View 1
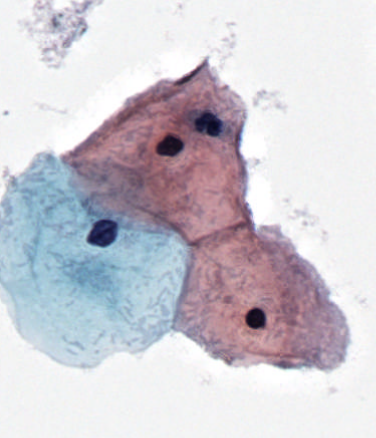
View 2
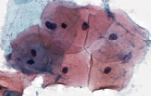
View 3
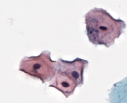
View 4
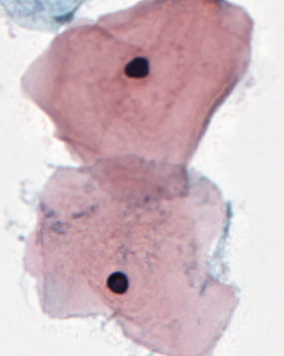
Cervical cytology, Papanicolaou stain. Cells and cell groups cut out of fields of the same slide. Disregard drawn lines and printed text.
View 1: superficial squamous cell(s)
View 2: superficial squamous cell(s)
View 3: superficial squamous cell(s)
View 4: superficial squamous cell(s)